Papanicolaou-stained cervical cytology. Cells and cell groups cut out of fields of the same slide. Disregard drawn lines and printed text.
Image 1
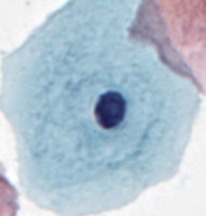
{"finding": "intermediate squamous cell(s)", "category": "normal cellular component"}
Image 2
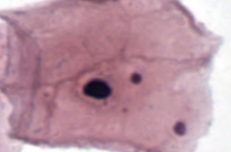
{"finding": "superficial squamous cell(s)", "category": "normal cellular component"}